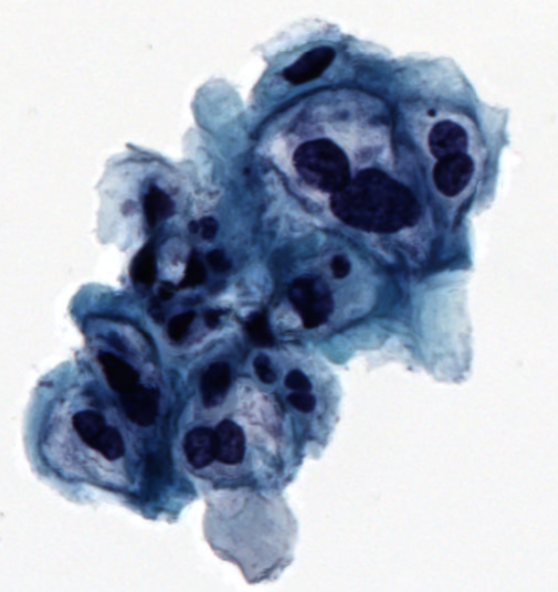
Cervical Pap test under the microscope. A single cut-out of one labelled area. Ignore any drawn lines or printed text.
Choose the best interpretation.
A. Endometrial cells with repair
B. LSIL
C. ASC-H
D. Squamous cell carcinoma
B. LSIL